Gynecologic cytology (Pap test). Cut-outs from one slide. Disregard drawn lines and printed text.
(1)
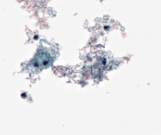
Fungal organisms morphologically consistent with Candida spp.
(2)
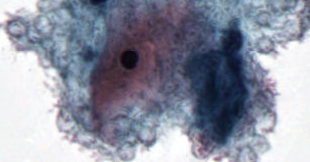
This shows squamous cell(s) with repair.
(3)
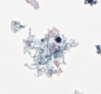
Fungal organisms morphologically consistent with Candida spp. Category: organism.
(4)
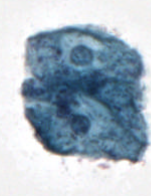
The finding here is atypical squamous cells of undetermined significance (ASC-US).
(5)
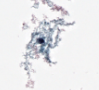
Fungal organisms morphologically consistent with Candida spp.
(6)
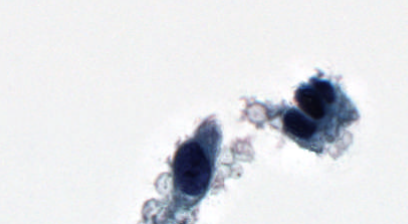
Atypical glandular cells, NOS.